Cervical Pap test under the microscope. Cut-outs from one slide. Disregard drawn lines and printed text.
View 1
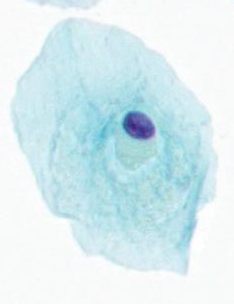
Finding: intermediate squamous cell(s)
Category: normal cellular component
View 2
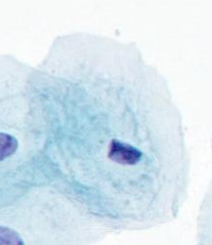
Finding: intermediate squamous cell(s)
Category: normal cellular component
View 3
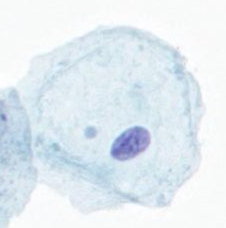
Finding: intermediate squamous cell(s)
Category: normal cellular component
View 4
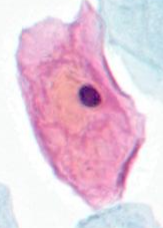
Finding: superficial squamous cell(s)
Category: normal cellular component
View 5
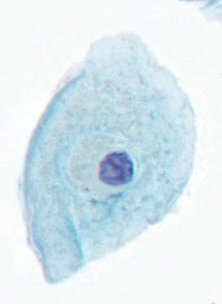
Finding: intermediate squamous cell(s)
Category: normal cellular component